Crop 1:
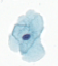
Cervical Pap test under the microscope.
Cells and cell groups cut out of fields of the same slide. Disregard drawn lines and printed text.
Intermediate squamous cell(s).
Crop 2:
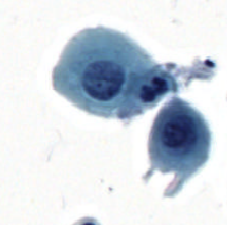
Squamous metaplasia. Category: non-neoplastic finding.
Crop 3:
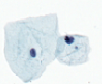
This shows intermediate squamous cell(s).
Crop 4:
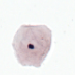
Interpretation: superficial squamous cell(s).